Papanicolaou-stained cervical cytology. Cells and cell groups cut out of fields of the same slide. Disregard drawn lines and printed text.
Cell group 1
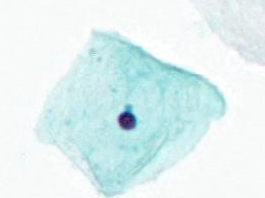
Seen here: superficial squamous cell(s) (category: normal cellular component).
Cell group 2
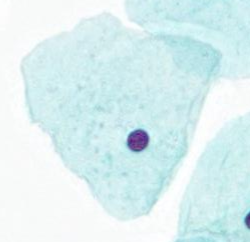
The finding here is superficial squamous cell(s).
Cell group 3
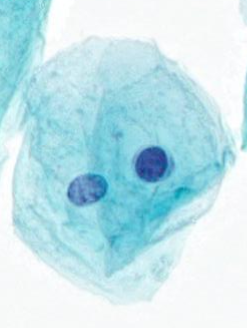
Intermediate squamous cell(s). Category: normal cellular component.
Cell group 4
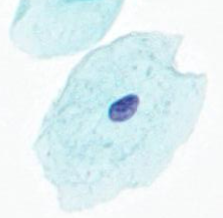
This shows intermediate squamous cell(s).
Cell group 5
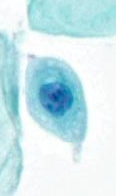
The finding here is squamous metaplasia.
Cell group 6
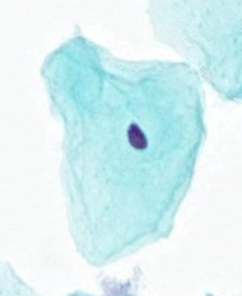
Interpretation: superficial squamous cell(s).